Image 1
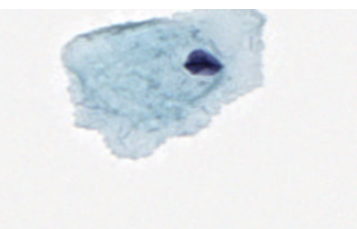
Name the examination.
Papanicolaou-stained cervical cytology.
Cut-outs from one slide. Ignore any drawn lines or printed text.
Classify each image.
This shows superficial squamous cell(s).
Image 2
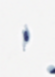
Interpretation: endocervical cell(s).
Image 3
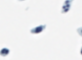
Endocervical cell(s). Category: normal cellular component.
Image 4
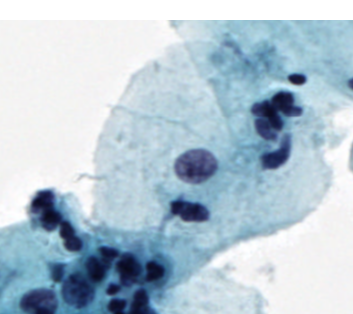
Seen here: intermediate squamous cell(s) (category: normal cellular component).
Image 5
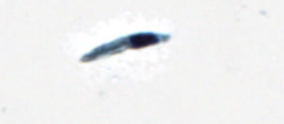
Endocervical cell(s).
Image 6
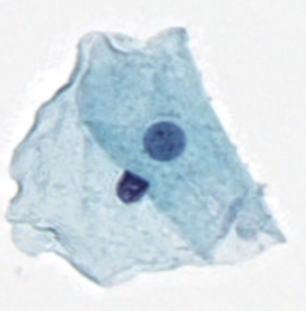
Seen here: intermediate squamous cell(s) (category: normal cellular component).